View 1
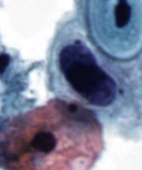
Gynecologic cytology (Pap test).
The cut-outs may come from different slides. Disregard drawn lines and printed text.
Atypical squamous cells, cannot exclude HSIL (ASC-H). Category: epithelial cell abnormality, squamous.
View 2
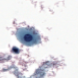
Interpretation: squamous metaplasia.